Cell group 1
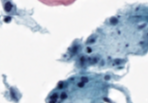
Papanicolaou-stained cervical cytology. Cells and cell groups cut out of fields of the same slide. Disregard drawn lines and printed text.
Finding: Trichomonas vaginalis
Category: organism
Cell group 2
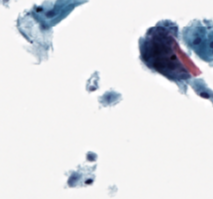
Finding: Trichomonas vaginalis
Category: organism
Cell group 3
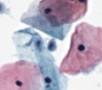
Finding: Trichomonas vaginalis
Category: organism
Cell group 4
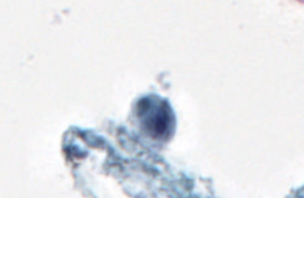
Finding: Trichomonas vaginalis
Category: organism
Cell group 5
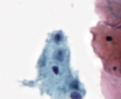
Finding: Trichomonas vaginalis
Category: organism